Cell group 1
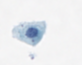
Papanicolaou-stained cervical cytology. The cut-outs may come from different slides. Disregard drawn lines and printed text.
Finding: parabasal cell(s)
Category: normal cellular component
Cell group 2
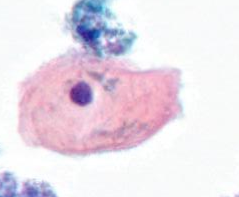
Finding: superficial squamous cell(s)
Category: normal cellular component
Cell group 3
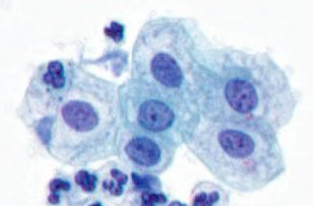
Finding: squamous metaplasia
Category: non-neoplastic finding